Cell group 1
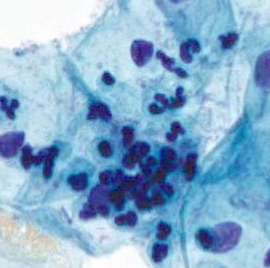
Cervical cytology, Papanicolaou stain.
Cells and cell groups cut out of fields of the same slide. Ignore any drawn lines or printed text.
Interpretation: polymorphonuclear neutrophil(s).
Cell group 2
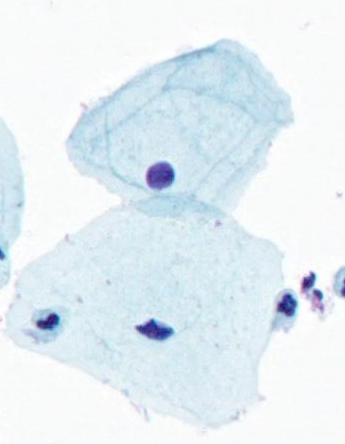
The finding here is superficial squamous cell(s).
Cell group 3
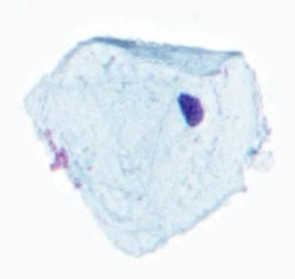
This shows intermediate squamous cell(s).
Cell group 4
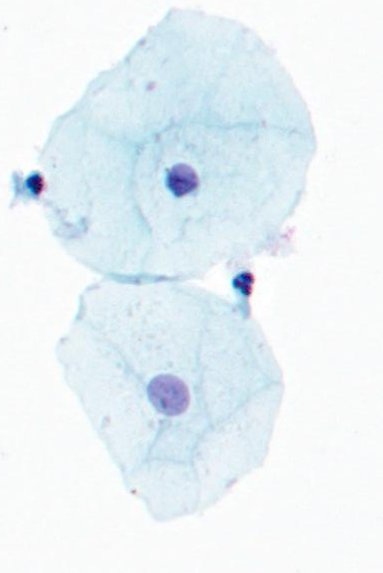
Seen here: intermediate squamous cell(s) (category: normal cellular component).
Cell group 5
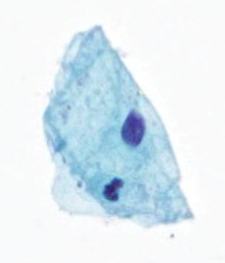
Seen here: intermediate squamous cell(s) (category: normal cellular component).